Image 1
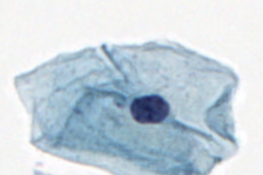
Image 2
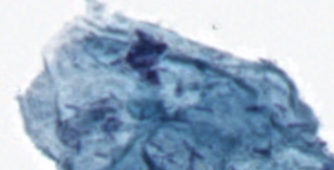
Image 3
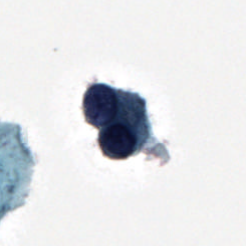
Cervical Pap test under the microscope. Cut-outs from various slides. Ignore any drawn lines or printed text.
{"image_1": "intermediate squamous cell(s)", "image_2": "superficial squamous cell(s)", "image_3": "atypical glandular cells, NOS"}